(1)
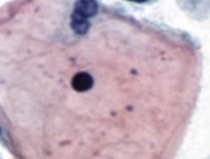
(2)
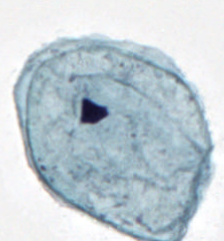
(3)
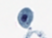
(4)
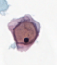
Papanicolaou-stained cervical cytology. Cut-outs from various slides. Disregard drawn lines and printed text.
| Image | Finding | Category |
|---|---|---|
| 1 | superficial squamous cell(s) | normal cellular component |
| 2 | superficial squamous cell(s) | normal cellular component |
| 3 | parabasal cell(s) | normal cellular component |
| 4 | superficial squamous cell(s) | normal cellular component |